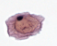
Cervical Pap test under the microscope.
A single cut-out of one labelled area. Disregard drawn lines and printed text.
Seen here: superficial squamous cell(s) (category: normal cellular component).